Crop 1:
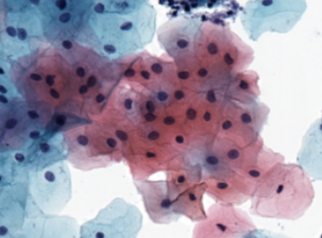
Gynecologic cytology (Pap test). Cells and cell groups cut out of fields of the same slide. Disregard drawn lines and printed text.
This shows superficial squamous cell(s).
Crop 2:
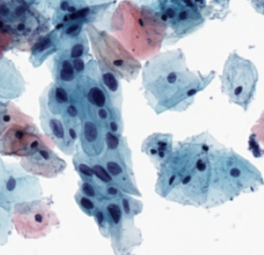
Seen here: low-grade squamous intraepithelial lesion (LSIL) (category: epithelial cell abnormality, squamous).
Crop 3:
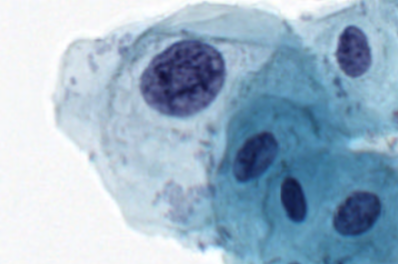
Interpretation: low-grade squamous intraepithelial lesion (LSIL).
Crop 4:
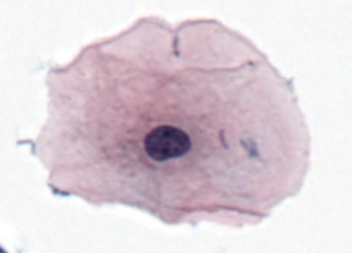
Interpretation: superficial squamous cell(s).
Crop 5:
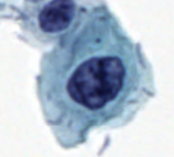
This shows low-grade squamous intraepithelial lesion (LSIL).
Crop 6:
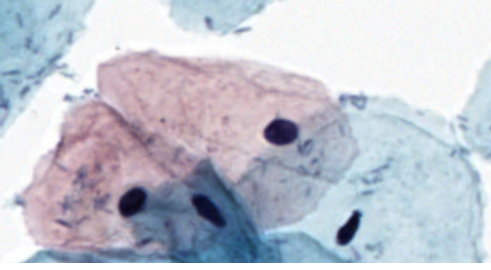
Read as superficial squamous cell(s).